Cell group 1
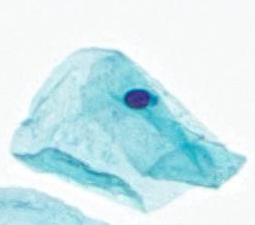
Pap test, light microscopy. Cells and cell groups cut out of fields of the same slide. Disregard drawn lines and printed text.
Seen here: superficial squamous cell(s) (category: normal cellular component).
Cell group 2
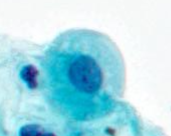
Interpretation: squamous metaplasia.
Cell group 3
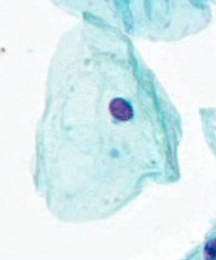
Superficial squamous cell(s). Category: normal cellular component.
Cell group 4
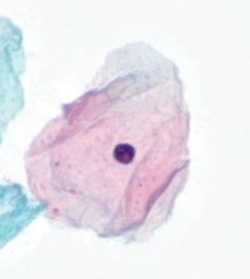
Seen here: superficial squamous cell(s) (category: normal cellular component).
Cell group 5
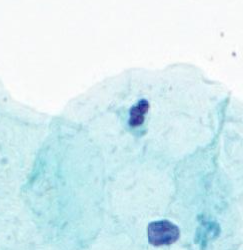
This shows superficial squamous cell(s).
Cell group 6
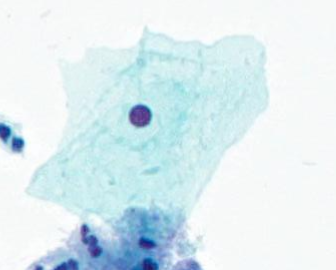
The finding here is superficial squamous cell(s).
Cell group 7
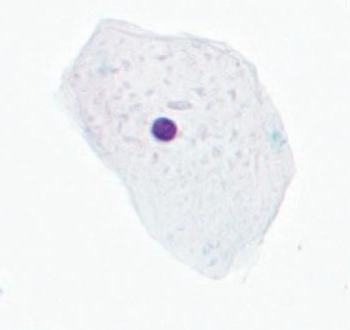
The finding here is superficial squamous cell(s).
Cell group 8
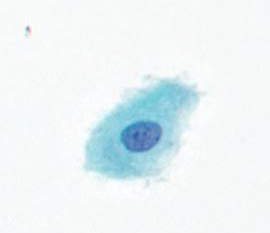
Squamous metaplasia.